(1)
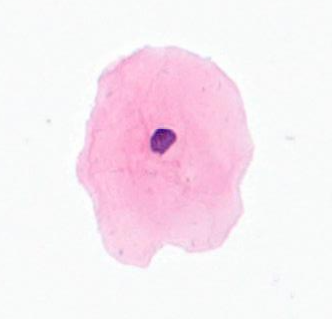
Gynecologic cytology (Pap test).
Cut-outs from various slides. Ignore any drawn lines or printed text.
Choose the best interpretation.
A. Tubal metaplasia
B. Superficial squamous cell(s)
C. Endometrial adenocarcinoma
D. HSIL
B. Superficial squamous cell(s)
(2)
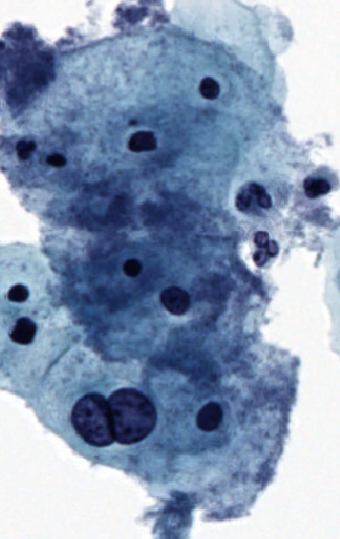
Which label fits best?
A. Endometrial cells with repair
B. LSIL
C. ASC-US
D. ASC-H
D. ASC-H
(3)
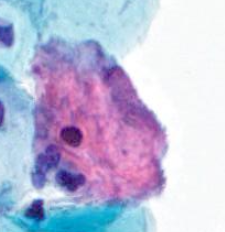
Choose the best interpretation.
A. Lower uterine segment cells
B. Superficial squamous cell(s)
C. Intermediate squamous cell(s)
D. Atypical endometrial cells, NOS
B. Superficial squamous cell(s)